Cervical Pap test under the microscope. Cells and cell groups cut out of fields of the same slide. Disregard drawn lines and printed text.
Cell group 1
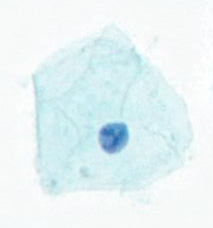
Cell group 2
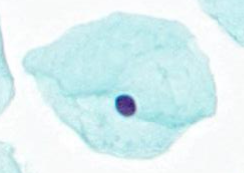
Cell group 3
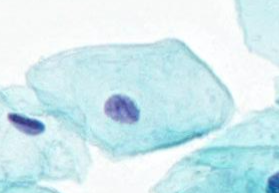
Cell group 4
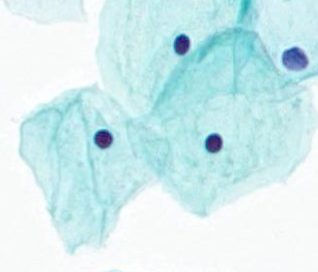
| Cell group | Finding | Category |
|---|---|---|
| 1 | intermediate squamous cell(s) | normal cellular component |
| 2 | superficial squamous cell(s) | normal cellular component |
| 3 | intermediate squamous cell(s) | normal cellular component |
| 4 | superficial squamous cell(s) | normal cellular component |